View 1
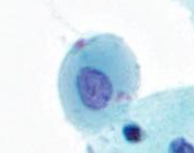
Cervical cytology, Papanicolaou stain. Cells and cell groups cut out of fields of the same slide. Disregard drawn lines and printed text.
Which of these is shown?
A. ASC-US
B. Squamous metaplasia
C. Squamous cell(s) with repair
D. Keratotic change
B. Squamous metaplasia
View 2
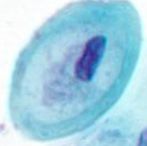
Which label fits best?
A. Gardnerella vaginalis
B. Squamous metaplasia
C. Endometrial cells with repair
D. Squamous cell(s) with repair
B. Squamous metaplasia
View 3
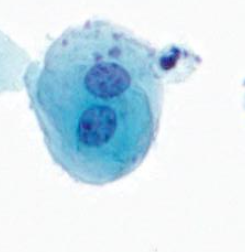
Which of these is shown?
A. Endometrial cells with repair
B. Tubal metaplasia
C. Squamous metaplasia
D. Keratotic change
C. Squamous metaplasia